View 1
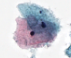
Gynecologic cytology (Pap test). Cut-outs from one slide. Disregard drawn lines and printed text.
Finding: superficial squamous cell(s)
Category: normal cellular component
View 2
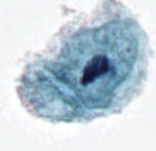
Finding: intermediate squamous cell(s)
Category: normal cellular component
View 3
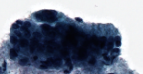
Finding: endocervical glandular cell(s)
Category: normal cellular component